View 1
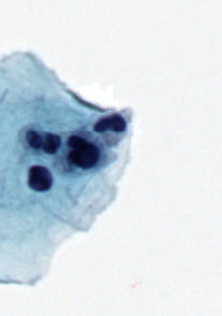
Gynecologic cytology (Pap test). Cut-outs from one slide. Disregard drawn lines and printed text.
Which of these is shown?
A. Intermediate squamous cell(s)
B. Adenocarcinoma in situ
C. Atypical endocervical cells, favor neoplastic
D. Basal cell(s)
A. Intermediate squamous cell(s)
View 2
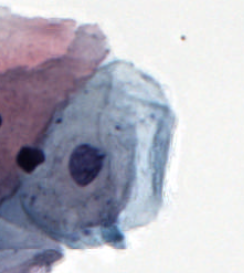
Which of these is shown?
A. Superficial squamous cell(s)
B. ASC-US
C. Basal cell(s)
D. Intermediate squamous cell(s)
D. Intermediate squamous cell(s)
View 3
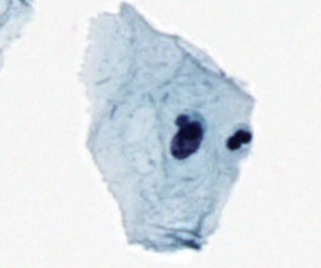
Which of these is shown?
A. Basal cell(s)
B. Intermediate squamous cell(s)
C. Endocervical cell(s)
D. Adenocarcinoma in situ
B. Intermediate squamous cell(s)